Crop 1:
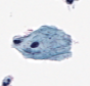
Gynecologic cytology (Pap test).
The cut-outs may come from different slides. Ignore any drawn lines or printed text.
{"finding": "intermediate squamous cell(s)", "category": "normal cellular component"}
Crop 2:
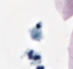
{"finding": "Trichomonas vaginalis", "category": "organism"}
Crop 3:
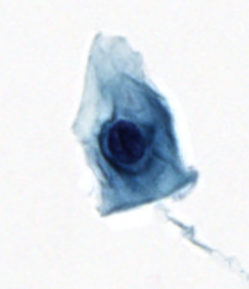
{"finding": "intermediate squamous cell(s)", "category": "normal cellular component"}
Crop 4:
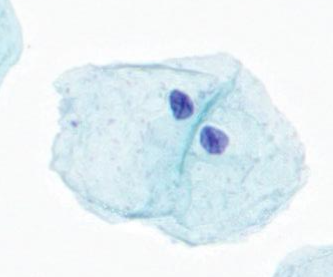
{"finding": "intermediate squamous cell(s)", "category": "normal cellular component"}
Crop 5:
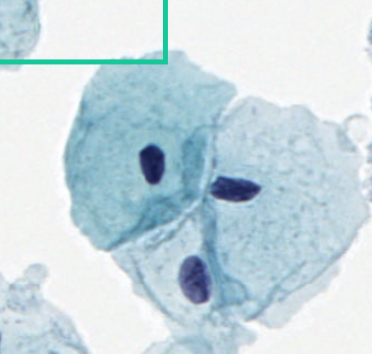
{"finding": "intermediate squamous cell(s)", "category": "normal cellular component"}
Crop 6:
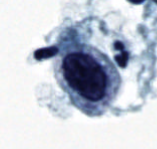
{"finding": "HSIL", "category": "epithelial cell abnormality, squamous"}
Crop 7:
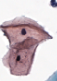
{"finding": "superficial squamous cell(s)", "category": "normal cellular component"}
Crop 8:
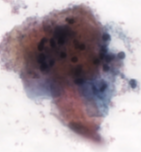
{"finding": "Gardnerella vaginalis", "category": "organism"}